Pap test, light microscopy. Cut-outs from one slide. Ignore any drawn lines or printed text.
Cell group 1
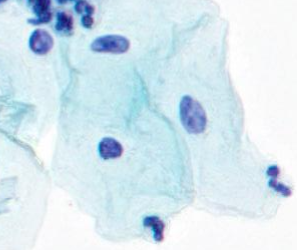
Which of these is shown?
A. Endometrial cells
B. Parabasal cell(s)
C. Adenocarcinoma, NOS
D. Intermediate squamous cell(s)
D. Intermediate squamous cell(s)
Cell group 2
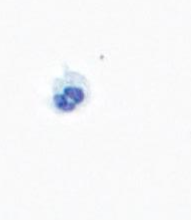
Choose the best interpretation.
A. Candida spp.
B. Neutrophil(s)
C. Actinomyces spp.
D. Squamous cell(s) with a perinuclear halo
B. Neutrophil(s)